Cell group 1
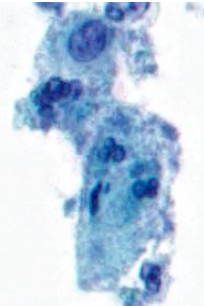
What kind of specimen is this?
Gynecologic cytology (Pap test).
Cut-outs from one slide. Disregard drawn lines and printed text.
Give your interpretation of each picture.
This shows Gardnerella vaginalis (shift in flora suggestive of bacterial vaginosis).
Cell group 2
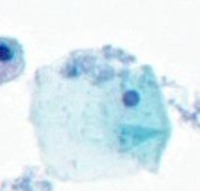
Interpretation: superficial squamous cell(s).
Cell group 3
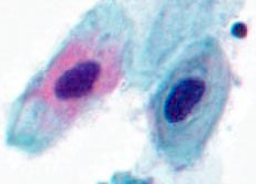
Interpretation: low-grade squamous intraepithelial lesion (LSIL).
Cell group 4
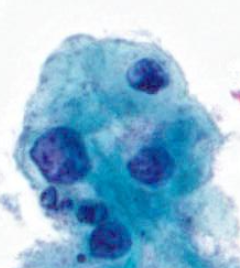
Low-grade squamous intraepithelial lesion (LSIL). Category: epithelial cell abnormality, squamous.
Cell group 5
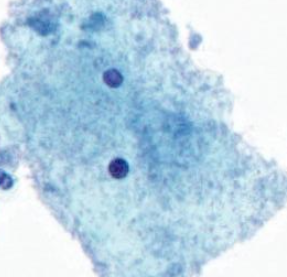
Read as Gardnerella vaginalis (shift in flora suggestive of bacterial vaginosis).
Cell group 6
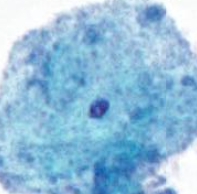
Seen here: Gardnerella vaginalis (shift in flora suggestive of bacterial vaginosis) (category: organism).
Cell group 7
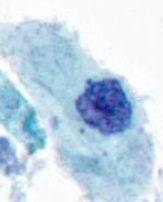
Low-grade squamous intraepithelial lesion (LSIL).
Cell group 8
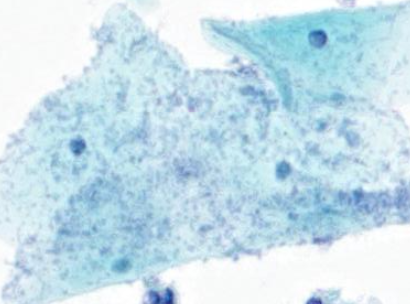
Interpretation: Gardnerella vaginalis (shift in flora suggestive of bacterial vaginosis).